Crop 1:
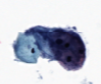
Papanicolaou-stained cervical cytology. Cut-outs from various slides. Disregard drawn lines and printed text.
The finding here is Gardnerella vaginalis.
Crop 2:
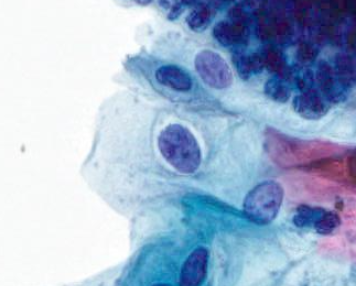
LSIL. Category: epithelial cell abnormality, squamous.
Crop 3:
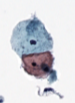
Interpretation: superficial squamous cell(s).
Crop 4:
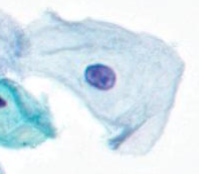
The finding here is intermediate squamous cell(s).
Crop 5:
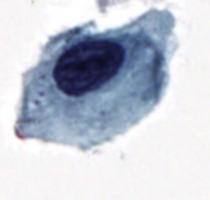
Interpretation: LSIL.
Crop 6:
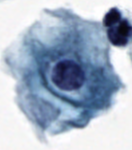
Interpretation: intermediate squamous cell(s).